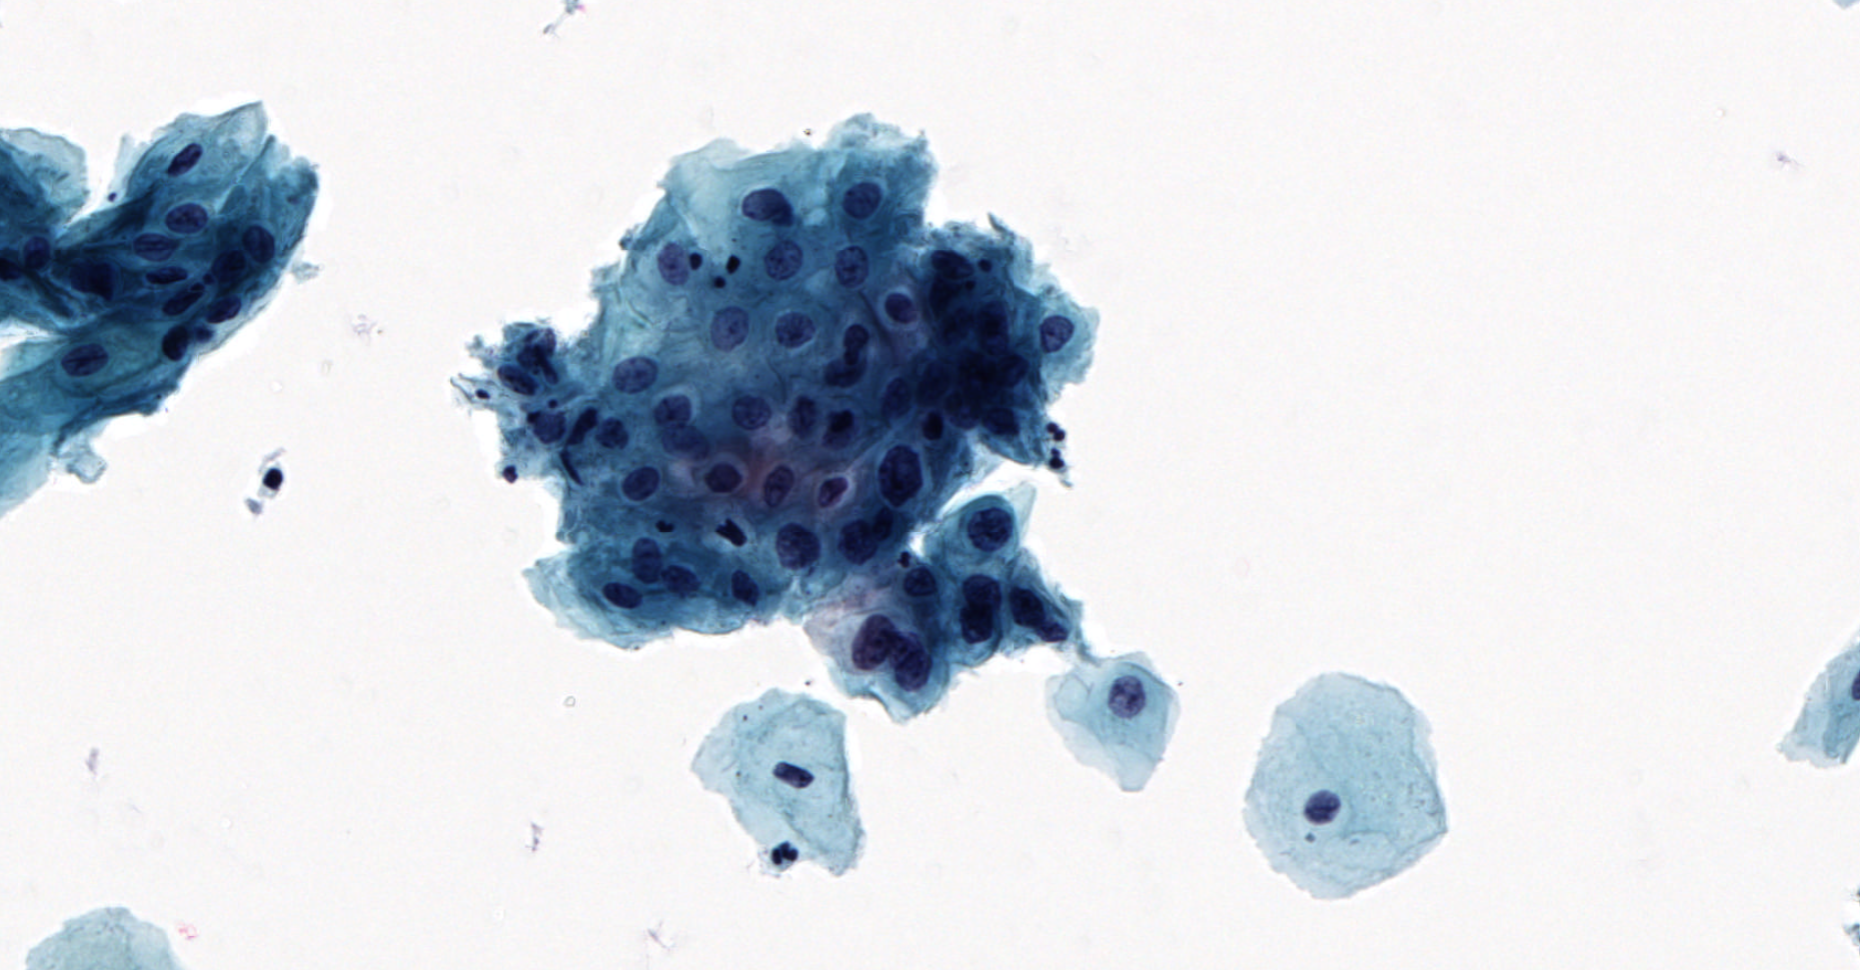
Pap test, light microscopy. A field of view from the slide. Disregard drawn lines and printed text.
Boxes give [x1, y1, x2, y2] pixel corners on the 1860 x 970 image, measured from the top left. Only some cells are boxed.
- [1222, 608, 1484, 925]: intermediate squamous cell(s)